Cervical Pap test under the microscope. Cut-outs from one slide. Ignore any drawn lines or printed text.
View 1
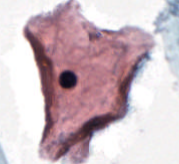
{"finding": "superficial squamous cell(s)", "category": "normal cellular component"}
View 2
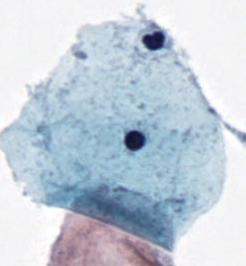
{"finding": "superficial squamous cell(s)", "category": "normal cellular component"}
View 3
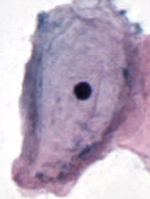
{"finding": "superficial squamous cell(s)", "category": "normal cellular component"}